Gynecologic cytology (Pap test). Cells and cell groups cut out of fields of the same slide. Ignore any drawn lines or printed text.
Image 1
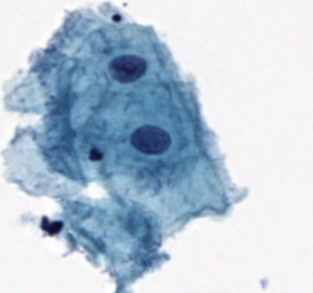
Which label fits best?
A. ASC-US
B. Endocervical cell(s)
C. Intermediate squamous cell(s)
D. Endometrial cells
C. Intermediate squamous cell(s)
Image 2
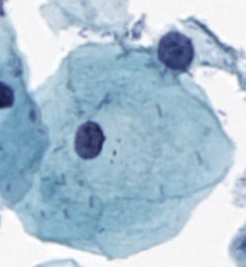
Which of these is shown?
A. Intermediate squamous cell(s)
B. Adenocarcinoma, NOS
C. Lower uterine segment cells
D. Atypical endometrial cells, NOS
A. Intermediate squamous cell(s)
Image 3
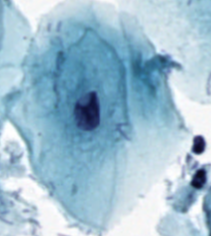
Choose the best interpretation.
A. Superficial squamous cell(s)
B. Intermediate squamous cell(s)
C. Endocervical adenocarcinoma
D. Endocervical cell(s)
B. Intermediate squamous cell(s)